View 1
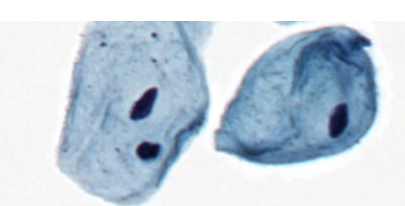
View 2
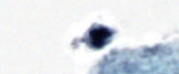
Cervical Pap test under the microscope.
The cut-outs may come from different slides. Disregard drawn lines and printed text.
View 1: superficial squamous cell(s)
View 2: neutrophil(s)